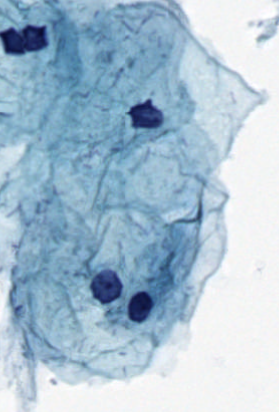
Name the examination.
Gynecologic cytology (Pap test).
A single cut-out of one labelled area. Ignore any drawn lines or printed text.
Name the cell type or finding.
Read as intermediate squamous cell(s).